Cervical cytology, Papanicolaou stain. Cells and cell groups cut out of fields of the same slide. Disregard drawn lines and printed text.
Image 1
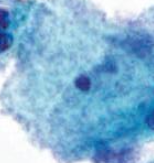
Read as Gardnerella vaginalis (shift in flora suggestive of bacterial vaginosis).
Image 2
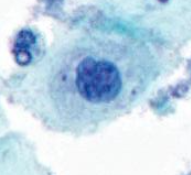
LSIL. Category: epithelial cell abnormality, squamous.
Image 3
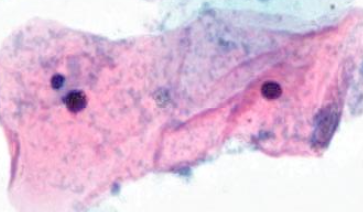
This shows Gardnerella vaginalis (shift in flora suggestive of bacterial vaginosis).